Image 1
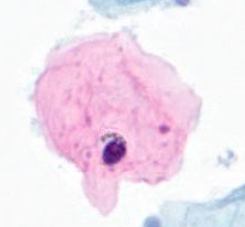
Papanicolaou-stained cervical cytology.
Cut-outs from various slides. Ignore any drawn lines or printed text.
Seen here: superficial squamous cell(s) (category: normal cellular component).
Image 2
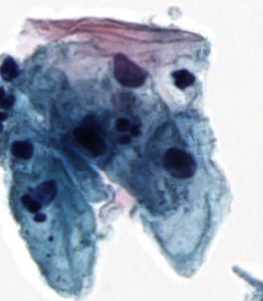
Interpretation: intermediate squamous cell(s).
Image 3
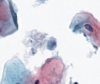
Read as Trichomonas vaginalis.
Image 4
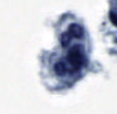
The finding here is neutrophil(s).